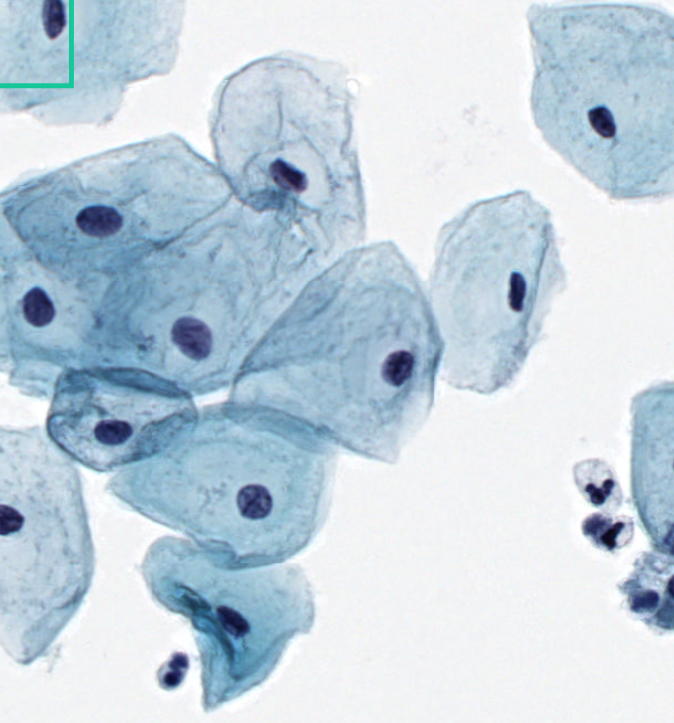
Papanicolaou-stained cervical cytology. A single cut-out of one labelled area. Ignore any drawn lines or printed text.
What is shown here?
Intermediate squamous cell(s). Category: normal cellular component.